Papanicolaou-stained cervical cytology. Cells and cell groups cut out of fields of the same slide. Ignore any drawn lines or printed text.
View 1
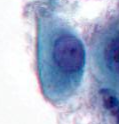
Finding: squamous metaplasia
Category: non-neoplastic finding
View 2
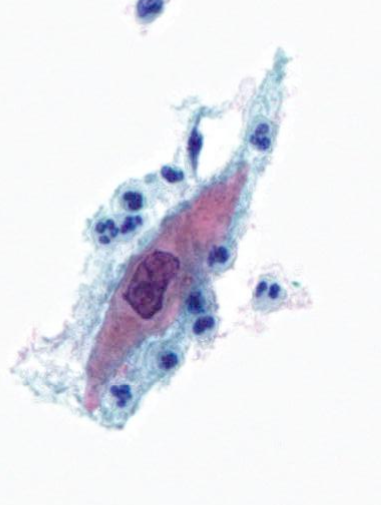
Finding: squamous cell carcinoma
Category: epithelial cell abnormality, squamous
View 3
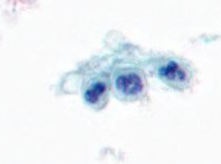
Finding: polymorphonuclear neutrophil(s)
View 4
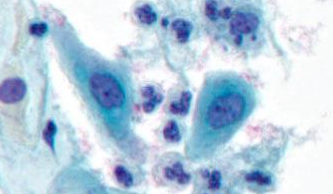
Finding: atypical squamous cells of undetermined significance (ASC-US)
Category: epithelial cell abnormality, squamous
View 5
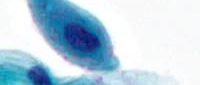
Finding: atypical squamous cells of undetermined significance (ASC-US)
Category: epithelial cell abnormality, squamous